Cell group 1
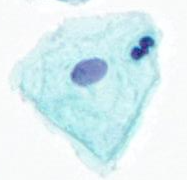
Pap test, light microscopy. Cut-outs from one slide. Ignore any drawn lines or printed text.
The finding here is intermediate squamous cell(s).
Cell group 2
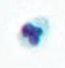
The finding here is polymorphonuclear neutrophil(s).
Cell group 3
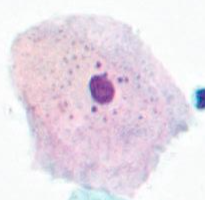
The finding here is superficial squamous cell(s).
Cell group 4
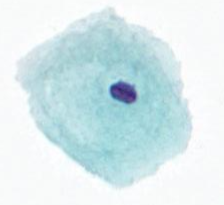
Superficial squamous cell(s). Category: normal cellular component.
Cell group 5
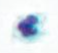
Interpretation: polymorphonuclear neutrophil(s).
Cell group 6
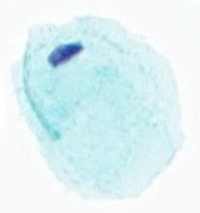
Seen here: superficial squamous cell(s) (category: normal cellular component).
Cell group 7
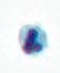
Polymorphonuclear neutrophil(s).
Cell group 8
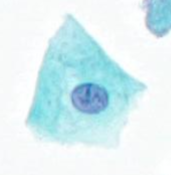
Intermediate squamous cell(s).